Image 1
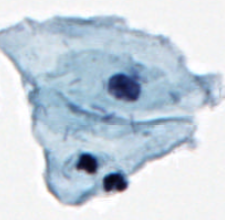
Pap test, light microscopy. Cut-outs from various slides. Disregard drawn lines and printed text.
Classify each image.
Read as intermediate squamous cell(s).
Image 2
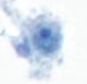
Interpretation: Trichomonas vaginalis.
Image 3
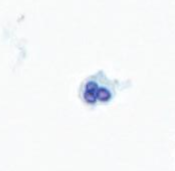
Read as neutrophil(s).
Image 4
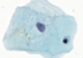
This shows intermediate squamous cell(s).
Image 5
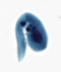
Interpretation: keratotic change.